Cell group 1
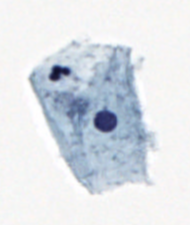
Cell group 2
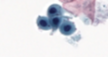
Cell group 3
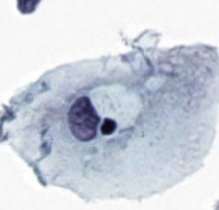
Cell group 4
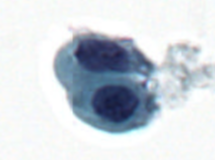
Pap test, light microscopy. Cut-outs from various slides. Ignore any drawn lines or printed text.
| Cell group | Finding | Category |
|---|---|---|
| 1 | intermediate squamous cell(s) | normal cellular component |
| 2 | squamous metaplasia | non-neoplastic finding |
| 3 | atypical squamous cells of undetermined significance (ASC-US) | epithelial cell abnormality, squamous |
| 4 | atypical squamous cells, cannot exclude HSIL (ASC-H) | epithelial cell abnormality, squamous |